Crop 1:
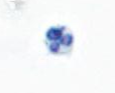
Papanicolaou-stained cervical cytology.
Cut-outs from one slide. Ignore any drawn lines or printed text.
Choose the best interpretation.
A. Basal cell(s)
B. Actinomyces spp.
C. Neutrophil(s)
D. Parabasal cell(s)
C. Neutrophil(s)
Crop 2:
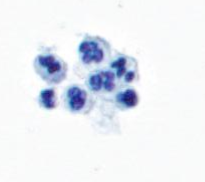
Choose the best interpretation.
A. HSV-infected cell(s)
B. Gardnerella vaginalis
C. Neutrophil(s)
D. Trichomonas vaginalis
C. Neutrophil(s)